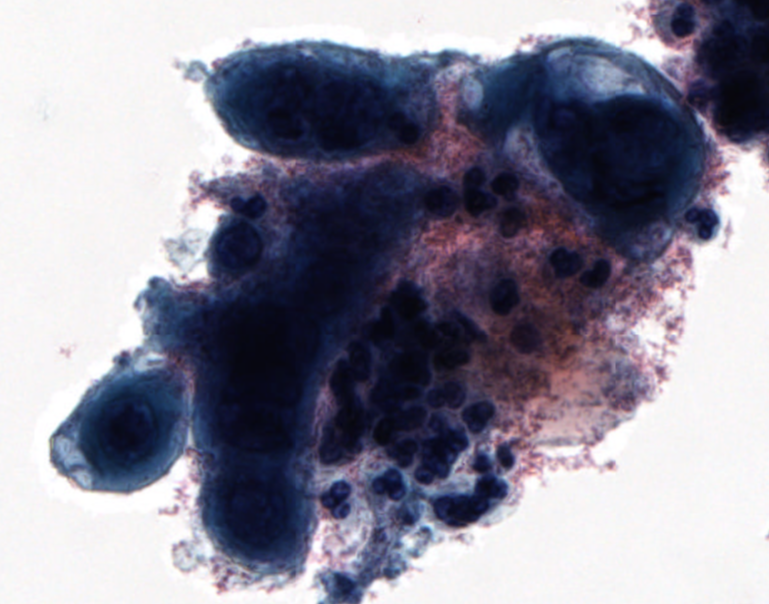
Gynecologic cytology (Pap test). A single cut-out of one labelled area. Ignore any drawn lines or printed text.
Finding: HSIL
Category: epithelial cell abnormality, squamous